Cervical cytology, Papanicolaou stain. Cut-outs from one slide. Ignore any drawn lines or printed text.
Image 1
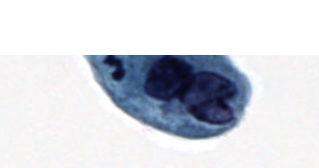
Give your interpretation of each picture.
HSIL.
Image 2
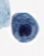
The finding here is ASC-US.
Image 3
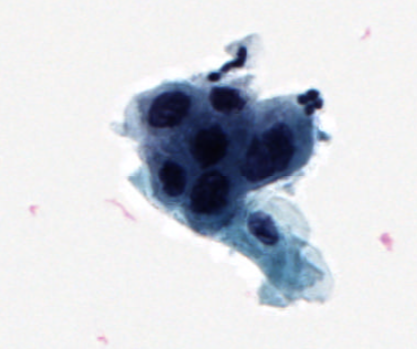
The finding here is HSIL.
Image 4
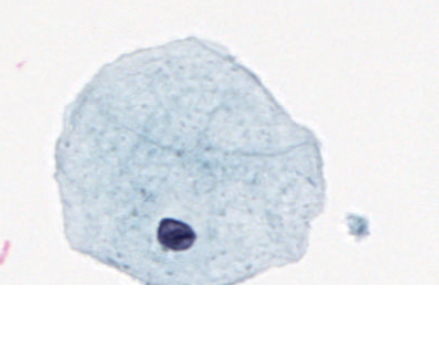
Intermediate squamous cell(s). Category: normal cellular component.
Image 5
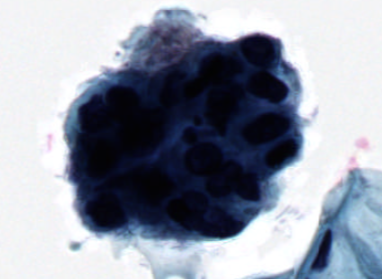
Read as HSIL.